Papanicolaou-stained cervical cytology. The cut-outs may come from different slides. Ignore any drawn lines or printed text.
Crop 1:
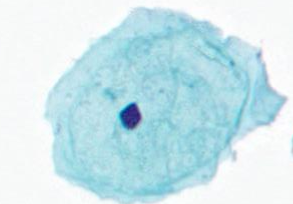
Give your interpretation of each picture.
Read as superficial squamous cell(s).
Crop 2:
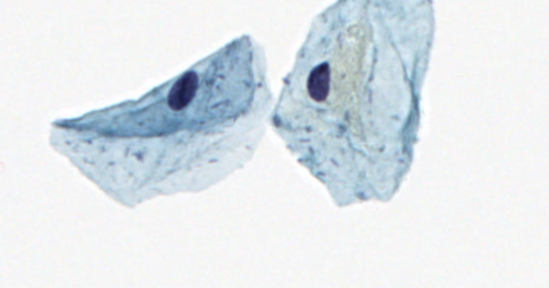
The finding here is intermediate squamous cell(s).
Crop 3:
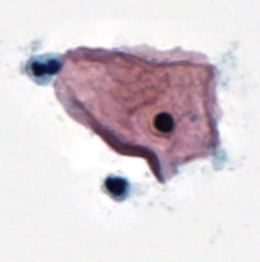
Seen here: superficial squamous cell(s) (category: normal cellular component).